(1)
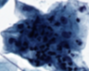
Pap test, light microscopy.
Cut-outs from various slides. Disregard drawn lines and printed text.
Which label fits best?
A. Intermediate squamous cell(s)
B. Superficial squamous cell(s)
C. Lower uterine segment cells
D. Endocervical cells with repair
A. Intermediate squamous cell(s)
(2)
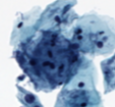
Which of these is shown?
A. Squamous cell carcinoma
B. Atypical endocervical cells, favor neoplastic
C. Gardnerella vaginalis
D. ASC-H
C. Gardnerella vaginalis